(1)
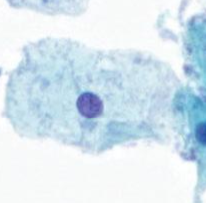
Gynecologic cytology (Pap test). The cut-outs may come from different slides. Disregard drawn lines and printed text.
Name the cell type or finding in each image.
Interpretation: intermediate squamous cell(s).
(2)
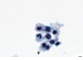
Polymorphonuclear neutrophil(s).
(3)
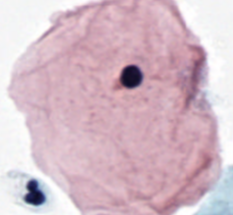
Superficial squamous cell(s). Category: normal cellular component.
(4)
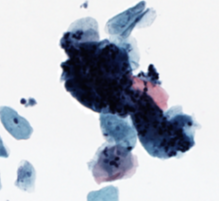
Shift in flora suggestive of bacterial vaginosis.